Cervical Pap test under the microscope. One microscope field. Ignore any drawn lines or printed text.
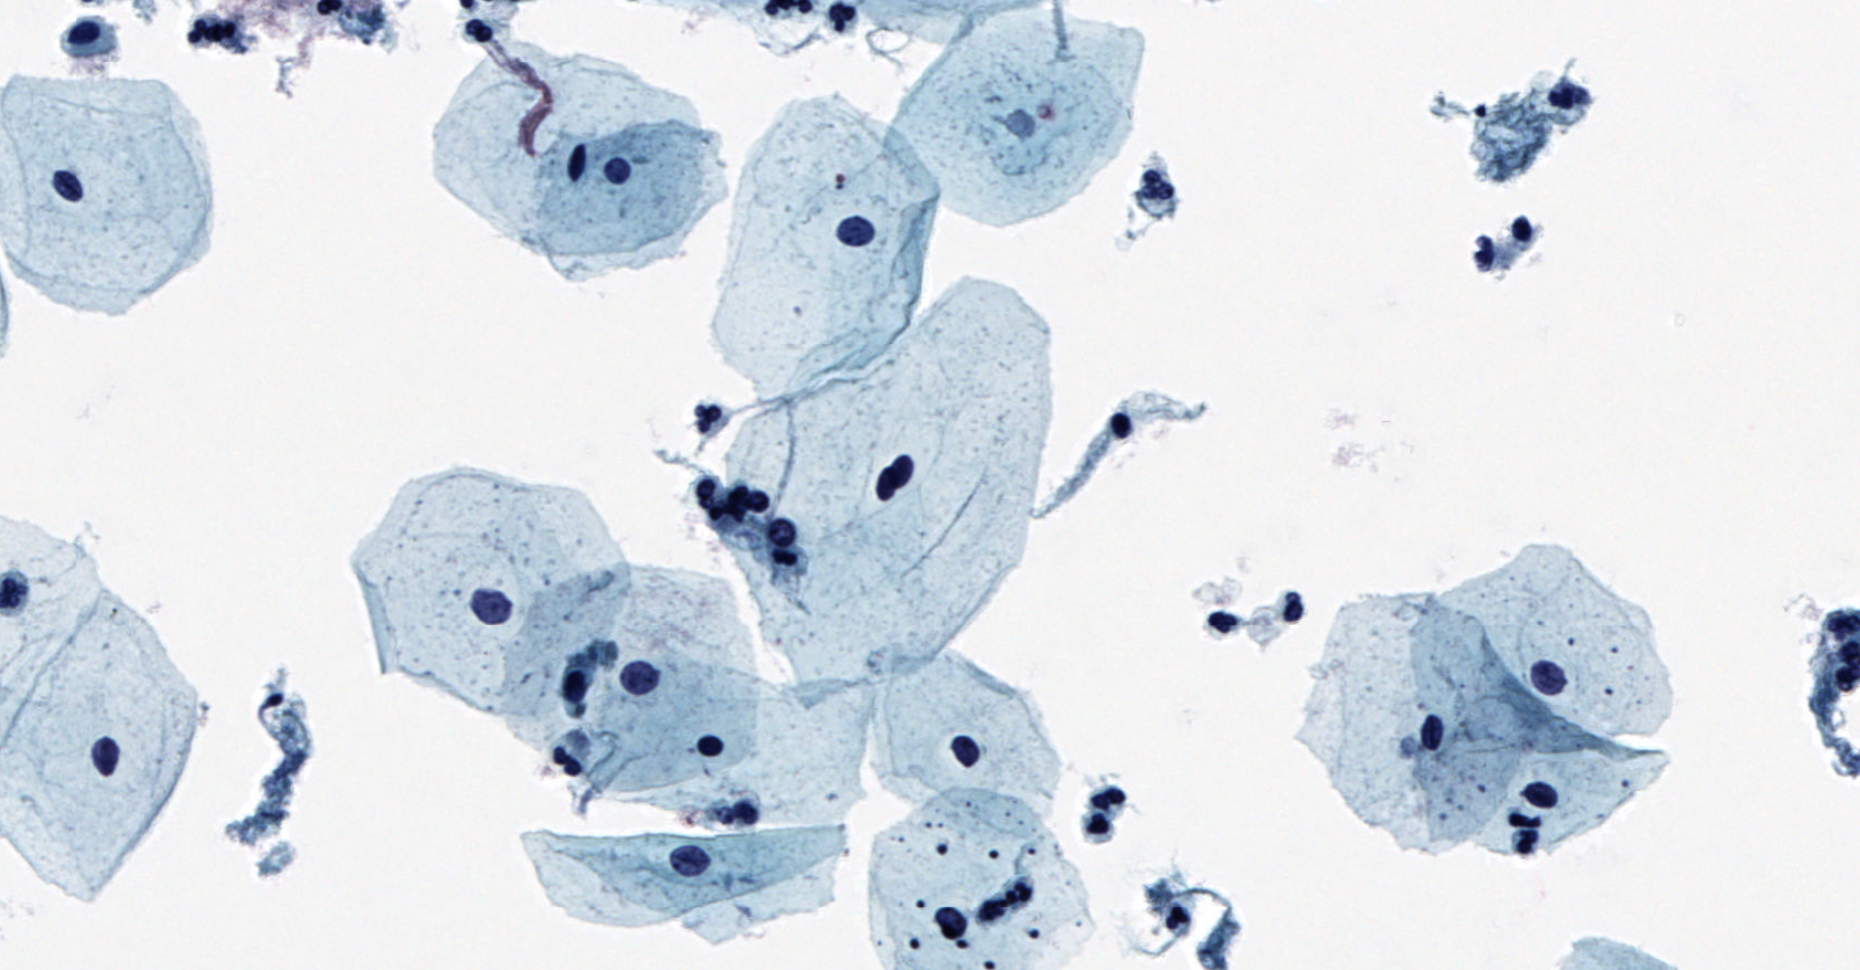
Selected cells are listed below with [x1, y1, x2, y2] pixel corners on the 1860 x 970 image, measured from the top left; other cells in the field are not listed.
1. Intermediate squamous cell(s): [2, 512, 264, 958]
2. Intermediate squamous cell(s): [13, 73, 262, 340]
3. Intermediate squamous cell(s): [341, 40, 1211, 932]
4. Intermediate squamous cell(s): [1305, 539, 1711, 866]
5. Neutrophil(s): [1812, 584, 1860, 770]